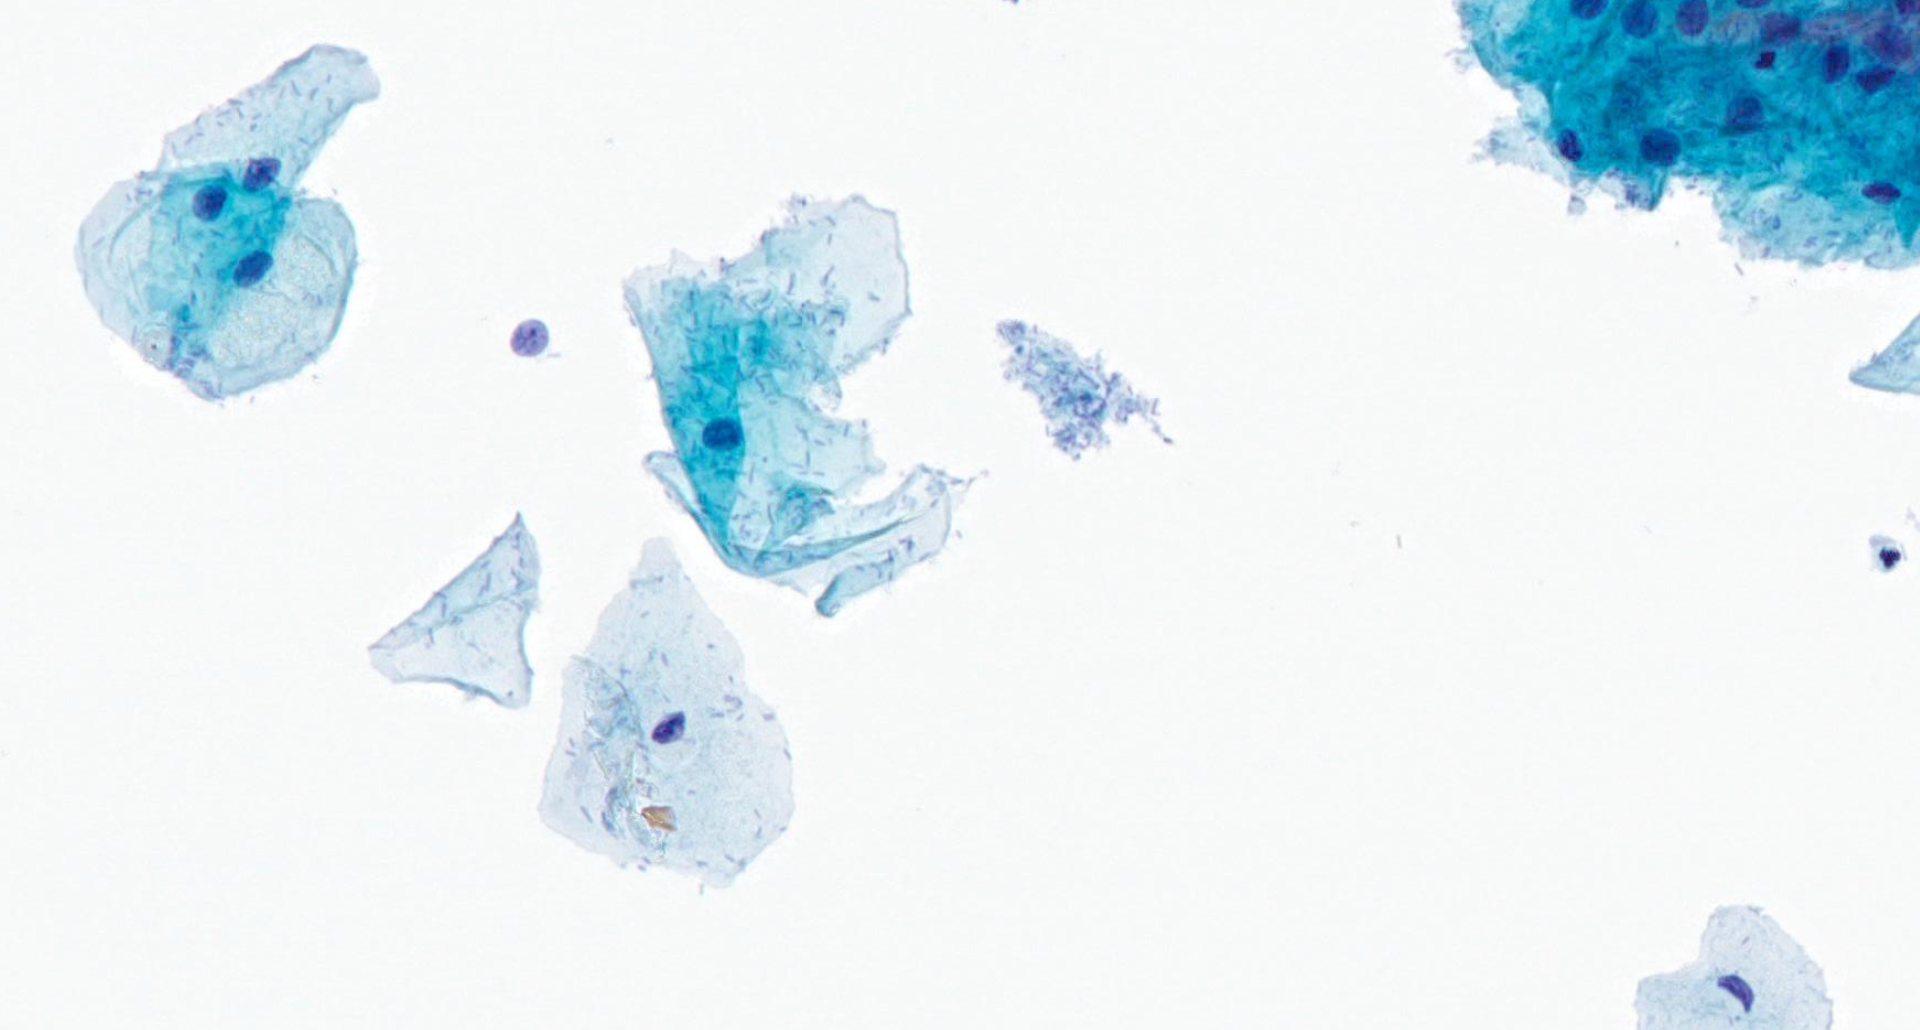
Papanicolaou-stained cervical cytology.
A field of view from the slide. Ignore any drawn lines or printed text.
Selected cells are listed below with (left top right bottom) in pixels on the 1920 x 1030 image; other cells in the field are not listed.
1. Intermediate squamous cell(s): (41 32 425 421)
2. Lymphocyte(s): (484 290 573 392)
3. Intermediate squamous cell(s): (508 527 867 932)
4. Intermediate squamous cell(s): (579 165 1011 640)